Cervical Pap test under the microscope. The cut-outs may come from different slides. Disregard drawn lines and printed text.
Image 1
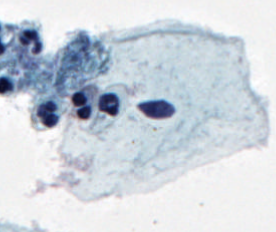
Intermediate squamous cell(s).
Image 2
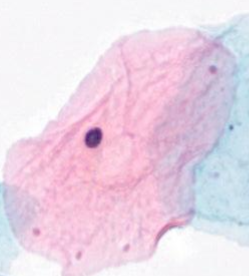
Interpretation: superficial squamous cell(s).
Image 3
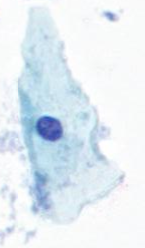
Seen here: intermediate squamous cell(s) (category: normal cellular component).
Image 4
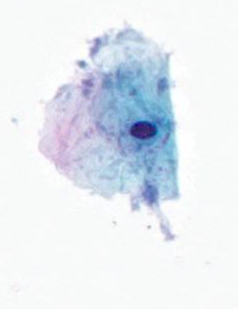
Gardnerella vaginalis (shift in flora suggestive of bacterial vaginosis).
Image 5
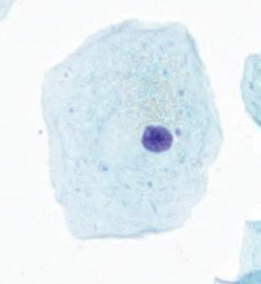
Read as intermediate squamous cell(s).